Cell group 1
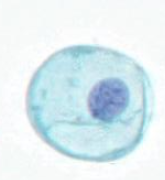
Cervical cytology, Papanicolaou stain.
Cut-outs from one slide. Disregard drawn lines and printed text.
Read as squamous metaplasia.
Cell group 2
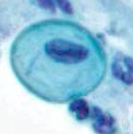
Interpretation: squamous metaplasia.